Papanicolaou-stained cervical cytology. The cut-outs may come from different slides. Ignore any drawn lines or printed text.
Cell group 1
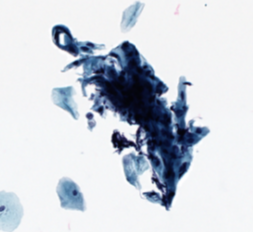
Squamous cell(s) with repair. Category: non-neoplastic finding.
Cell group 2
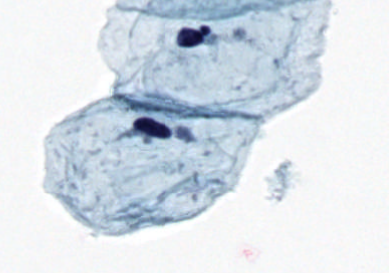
Superficial squamous cell(s). Category: normal cellular component.
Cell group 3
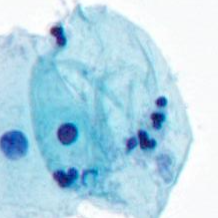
Superficial squamous cell(s). Category: normal cellular component.
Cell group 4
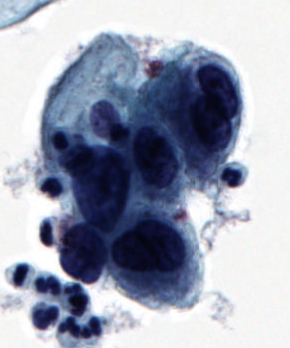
This shows HSIL.